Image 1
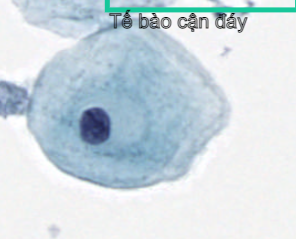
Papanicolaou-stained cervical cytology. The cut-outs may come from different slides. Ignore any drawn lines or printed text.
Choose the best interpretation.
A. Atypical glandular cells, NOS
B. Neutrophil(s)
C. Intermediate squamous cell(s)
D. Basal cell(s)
C. Intermediate squamous cell(s)
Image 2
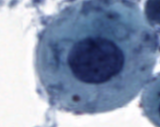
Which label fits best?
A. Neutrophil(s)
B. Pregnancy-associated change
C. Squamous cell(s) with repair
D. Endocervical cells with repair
C. Squamous cell(s) with repair